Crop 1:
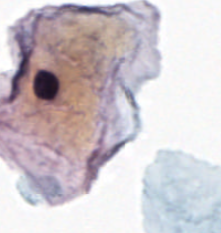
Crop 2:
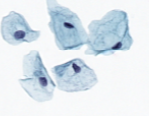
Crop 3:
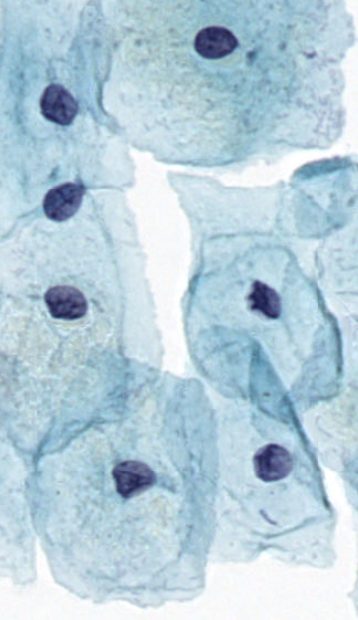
Cervical cytology, Papanicolaou stain.
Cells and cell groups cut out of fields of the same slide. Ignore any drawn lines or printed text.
Crop 1: superficial squamous cell(s)
Crop 2: intermediate squamous cell(s)
Crop 3: intermediate squamous cell(s)